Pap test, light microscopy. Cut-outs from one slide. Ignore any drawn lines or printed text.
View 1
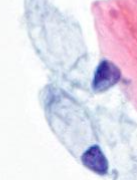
Read as endocervical glandular cell(s).
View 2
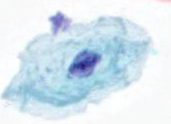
The finding here is intermediate squamous cell(s).
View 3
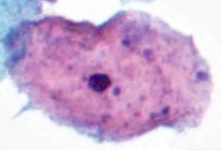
Superficial squamous cell(s). Category: normal cellular component.
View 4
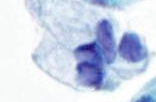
The finding here is endocervical glandular cell(s).
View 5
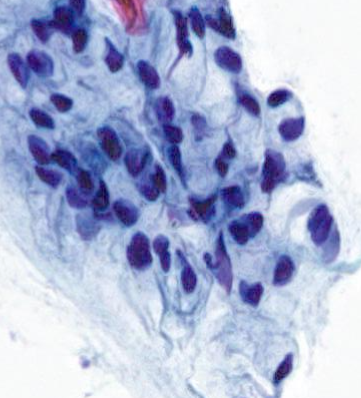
Interpretation: endocervical glandular cell(s).
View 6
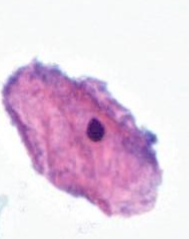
Superficial squamous cell(s). Category: normal cellular component.
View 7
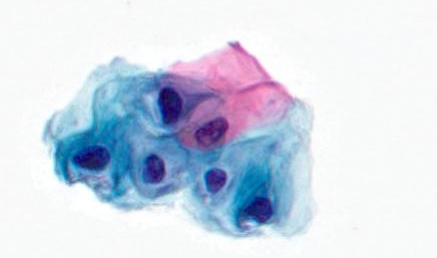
Seen here: LSIL (category: epithelial cell abnormality, squamous).
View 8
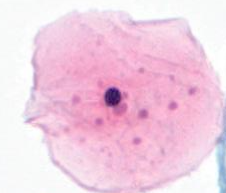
This shows superficial squamous cell(s).